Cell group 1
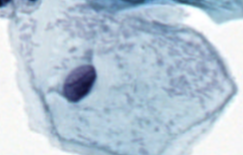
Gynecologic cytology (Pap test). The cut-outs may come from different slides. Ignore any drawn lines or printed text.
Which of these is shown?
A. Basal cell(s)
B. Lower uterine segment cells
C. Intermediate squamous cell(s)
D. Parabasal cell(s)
C. Intermediate squamous cell(s)
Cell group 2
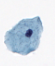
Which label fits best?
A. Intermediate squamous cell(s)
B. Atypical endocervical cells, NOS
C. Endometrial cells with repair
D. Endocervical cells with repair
A. Intermediate squamous cell(s)
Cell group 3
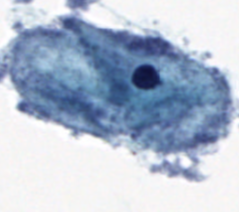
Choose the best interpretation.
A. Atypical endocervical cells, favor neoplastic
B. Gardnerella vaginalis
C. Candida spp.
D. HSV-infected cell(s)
B. Gardnerella vaginalis